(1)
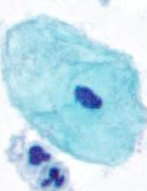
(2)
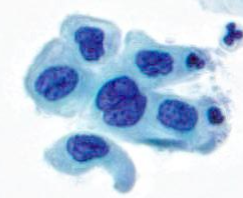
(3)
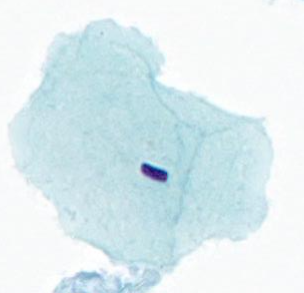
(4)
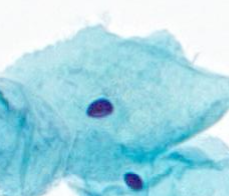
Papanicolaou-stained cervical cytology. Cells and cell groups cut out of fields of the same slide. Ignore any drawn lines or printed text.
Image 1: superficial squamous cell(s)
Image 2: HSIL
Image 3: superficial squamous cell(s)
Image 4: superficial squamous cell(s)